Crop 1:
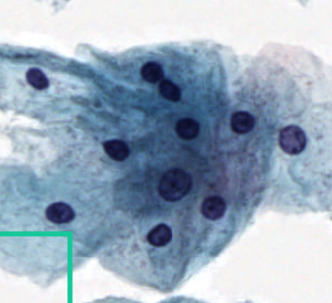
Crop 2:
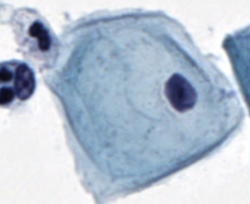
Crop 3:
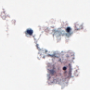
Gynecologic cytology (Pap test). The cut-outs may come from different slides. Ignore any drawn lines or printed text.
Crop 1: Gardnerella vaginalis (shift in flora suggestive of bacterial vaginosis)
Crop 2: intermediate squamous cell(s)
Crop 3: fungal organisms morphologically consistent with Candida spp.